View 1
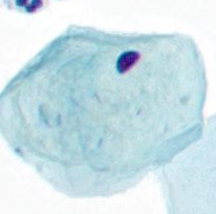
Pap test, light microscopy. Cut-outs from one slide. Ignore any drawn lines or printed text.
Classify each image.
This shows superficial squamous cell(s).
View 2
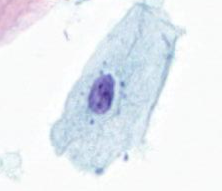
Intermediate squamous cell(s).
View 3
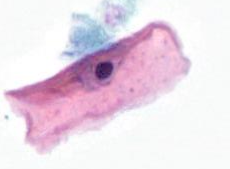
Superficial squamous cell(s).
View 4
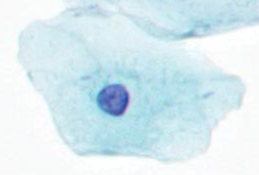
This shows intermediate squamous cell(s).